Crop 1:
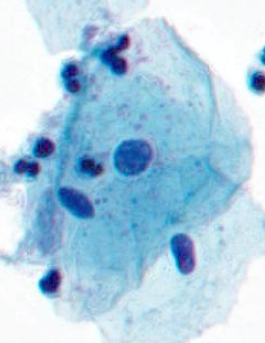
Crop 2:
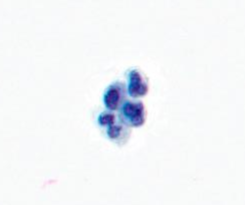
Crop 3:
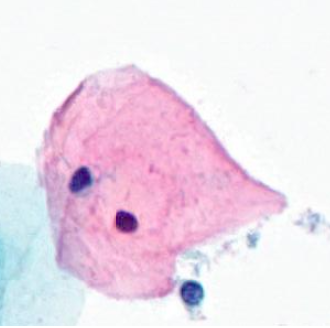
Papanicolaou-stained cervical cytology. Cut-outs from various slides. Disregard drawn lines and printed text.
Crop 1: intermediate squamous cell(s)
Crop 2: neutrophil(s)
Crop 3: superficial squamous cell(s)